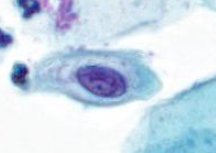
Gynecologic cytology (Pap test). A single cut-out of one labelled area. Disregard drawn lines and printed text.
Read as ASC-H.